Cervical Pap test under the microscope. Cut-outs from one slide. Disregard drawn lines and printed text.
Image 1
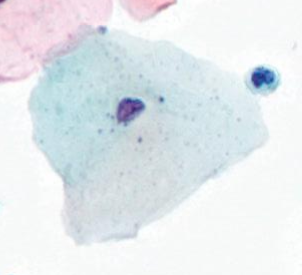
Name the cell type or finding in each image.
This shows superficial squamous cell(s).
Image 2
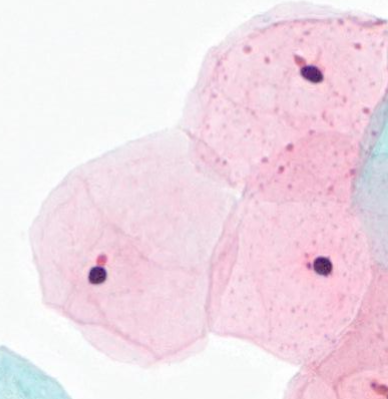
Interpretation: superficial squamous cell(s).
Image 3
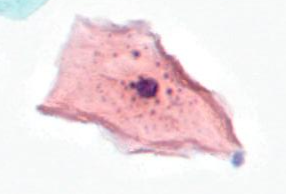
Superficial squamous cell(s). Category: normal cellular component.
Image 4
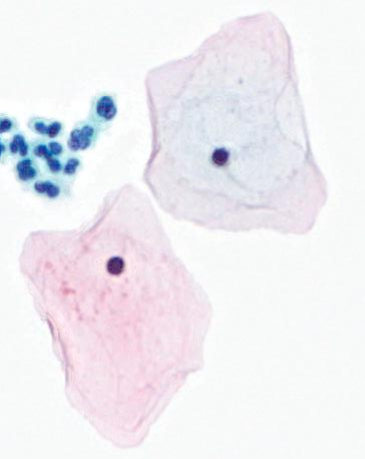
Interpretation: superficial squamous cell(s).
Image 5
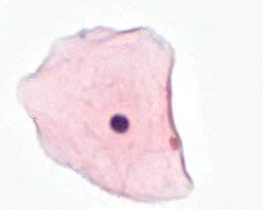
The finding here is superficial squamous cell(s).